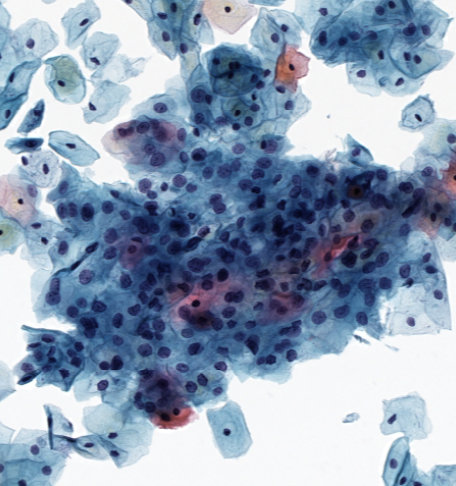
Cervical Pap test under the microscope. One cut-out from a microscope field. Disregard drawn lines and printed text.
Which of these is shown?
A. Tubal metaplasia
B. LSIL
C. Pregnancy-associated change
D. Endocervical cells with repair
B. LSIL